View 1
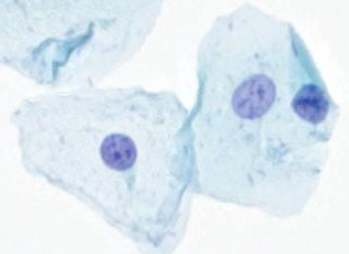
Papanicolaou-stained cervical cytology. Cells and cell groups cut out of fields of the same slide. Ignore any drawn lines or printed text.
Finding: intermediate squamous cell(s)
Category: normal cellular component
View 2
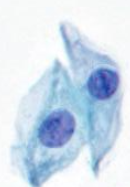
Finding: intermediate squamous cell(s)
Category: normal cellular component
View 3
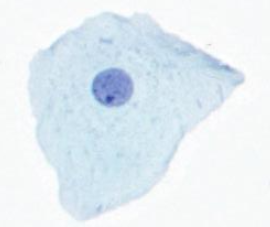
Finding: intermediate squamous cell(s)
Category: normal cellular component
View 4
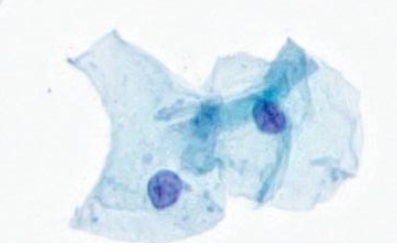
Finding: intermediate squamous cell(s)
Category: normal cellular component
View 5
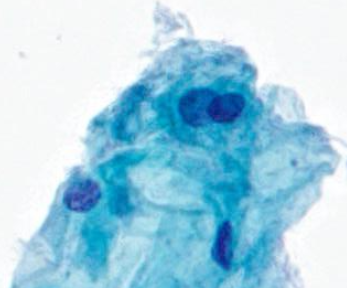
Finding: intermediate squamous cell(s)
Category: normal cellular component